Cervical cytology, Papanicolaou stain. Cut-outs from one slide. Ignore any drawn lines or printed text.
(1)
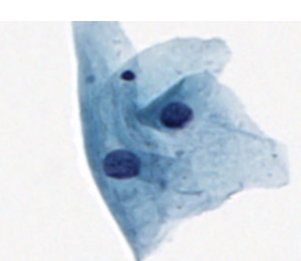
Interpretation: intermediate squamous cell(s).
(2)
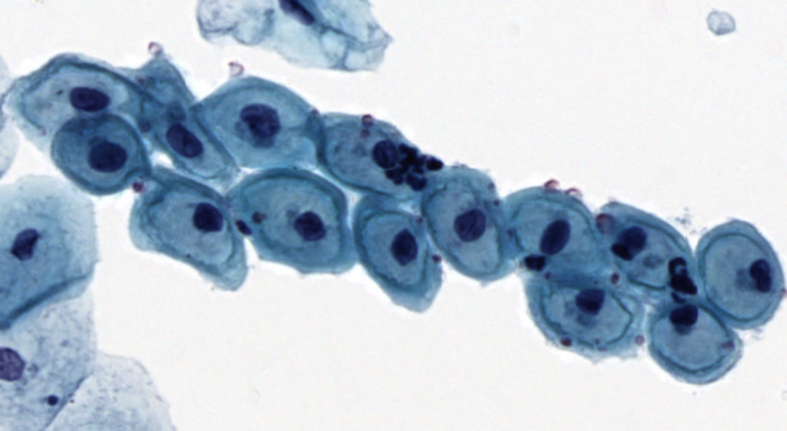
Squamous metaplasia.
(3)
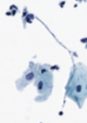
Interpretation: fungal organisms morphologically consistent with Candida spp.
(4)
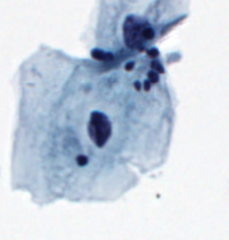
Interpretation: intermediate squamous cell(s).
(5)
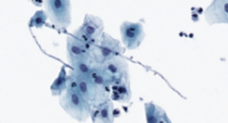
Seen here: fungal organisms morphologically consistent with Candida spp. (category: organism).
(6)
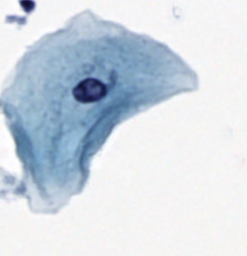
Intermediate squamous cell(s).